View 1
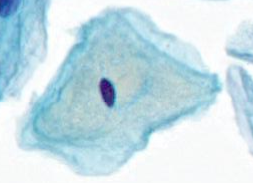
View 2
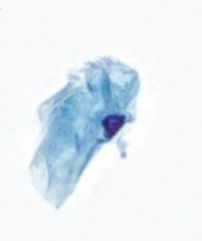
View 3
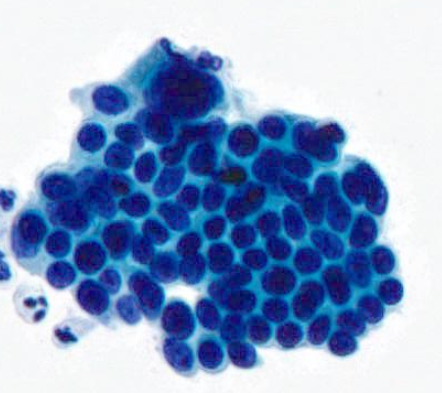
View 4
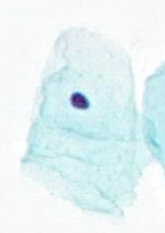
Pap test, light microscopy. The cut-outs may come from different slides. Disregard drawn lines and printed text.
View 1: superficial squamous cell(s)
View 2: superficial squamous cell(s)
View 3: endocervical adenocarcinoma
View 4: superficial squamous cell(s)